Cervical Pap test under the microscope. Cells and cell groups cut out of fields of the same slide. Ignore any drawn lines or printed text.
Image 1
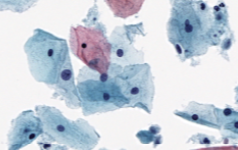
Read as Gardnerella vaginalis.
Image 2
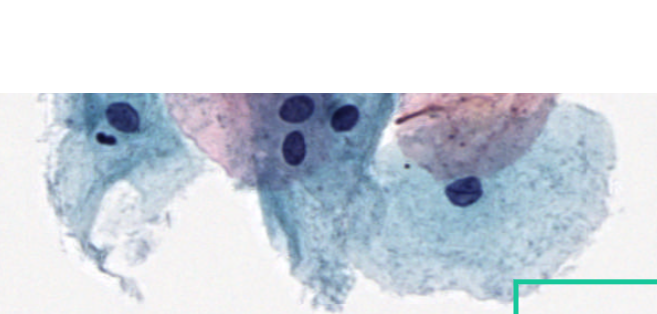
Interpretation: Gardnerella vaginalis.
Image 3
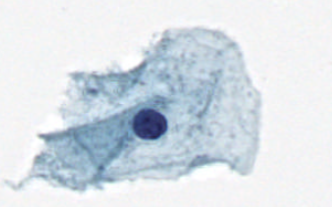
Seen here: intermediate squamous cell(s) (category: normal cellular component).